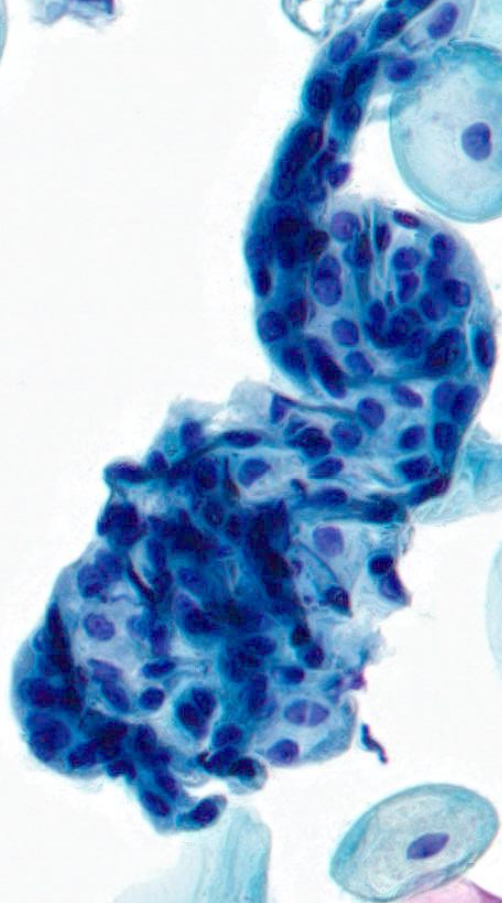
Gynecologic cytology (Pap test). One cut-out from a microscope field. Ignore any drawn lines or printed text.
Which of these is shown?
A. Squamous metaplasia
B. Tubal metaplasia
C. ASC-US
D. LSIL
A. Squamous metaplasia